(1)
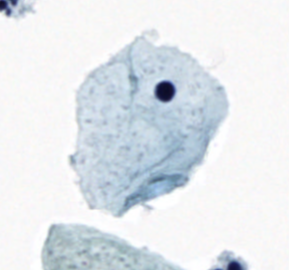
Pap test, light microscopy.
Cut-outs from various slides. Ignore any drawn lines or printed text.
Interpretation: superficial squamous cell(s).
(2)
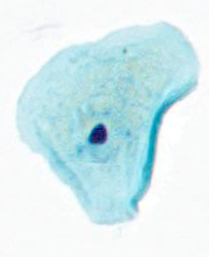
Interpretation: superficial squamous cell(s).
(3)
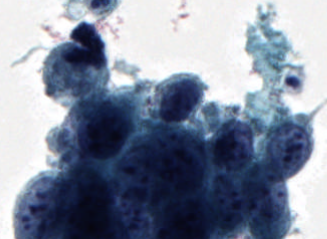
HSIL. Category: epithelial cell abnormality, squamous.
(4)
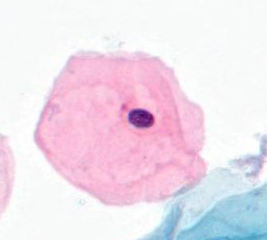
Superficial squamous cell(s). Category: normal cellular component.
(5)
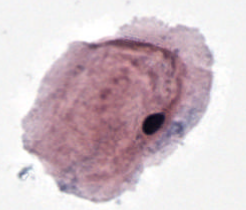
Read as superficial squamous cell(s).
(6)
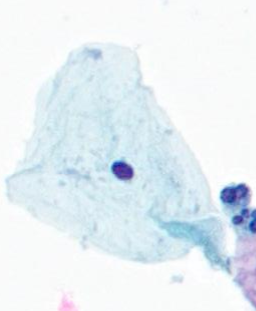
Read as intermediate squamous cell(s).